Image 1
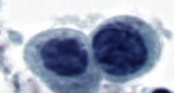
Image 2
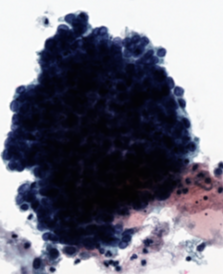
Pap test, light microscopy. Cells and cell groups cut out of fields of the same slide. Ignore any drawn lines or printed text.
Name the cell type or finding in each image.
Image 1: HSIL
Image 2: endometrial cells